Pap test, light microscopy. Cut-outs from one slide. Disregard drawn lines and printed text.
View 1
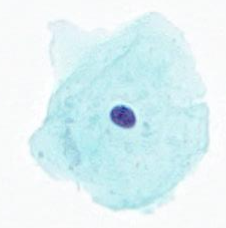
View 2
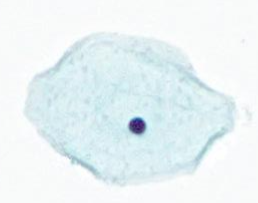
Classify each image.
View 1: intermediate squamous cell(s)
View 2: superficial squamous cell(s)